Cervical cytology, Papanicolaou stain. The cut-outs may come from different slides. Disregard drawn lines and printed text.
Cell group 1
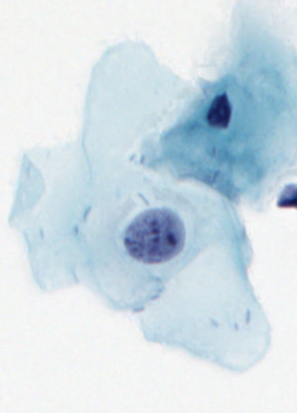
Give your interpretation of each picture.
Seen here: intermediate squamous cell(s) (category: normal cellular component).
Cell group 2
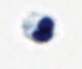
Interpretation: polymorphonuclear neutrophil(s).
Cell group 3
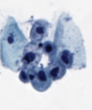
Atypical squamous cells of undetermined significance (ASC-US). Category: epithelial cell abnormality, squamous.